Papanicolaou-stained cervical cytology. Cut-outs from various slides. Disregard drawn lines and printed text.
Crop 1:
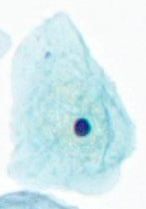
Read as superficial squamous cell(s).
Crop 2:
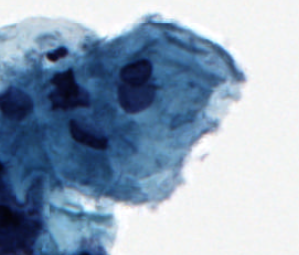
This shows intermediate squamous cell(s).
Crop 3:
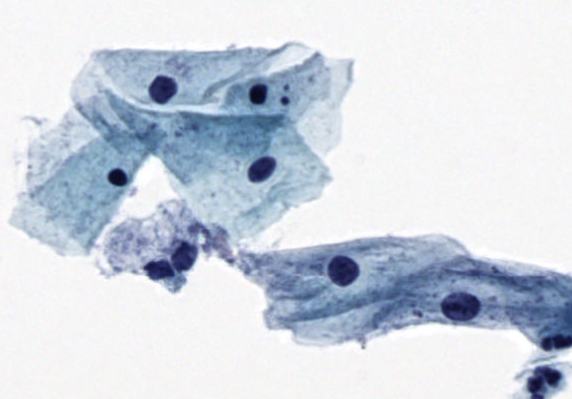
This shows intermediate squamous cell(s).
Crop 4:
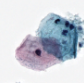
The finding here is superficial squamous cell(s).
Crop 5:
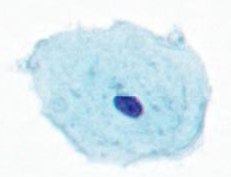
Interpretation: intermediate squamous cell(s).
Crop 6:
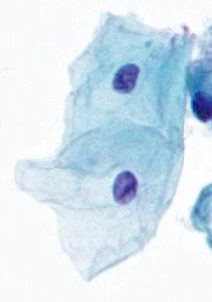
Seen here: intermediate squamous cell(s) (category: normal cellular component).
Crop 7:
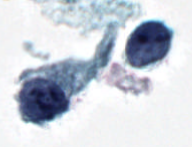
The finding here is high-grade squamous intraepithelial lesion (HSIL).
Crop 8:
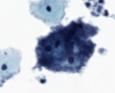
Read as Gardnerella vaginalis.